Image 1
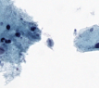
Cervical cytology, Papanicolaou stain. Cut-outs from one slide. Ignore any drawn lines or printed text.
Seen here: Trichomonas vaginalis (category: organism).
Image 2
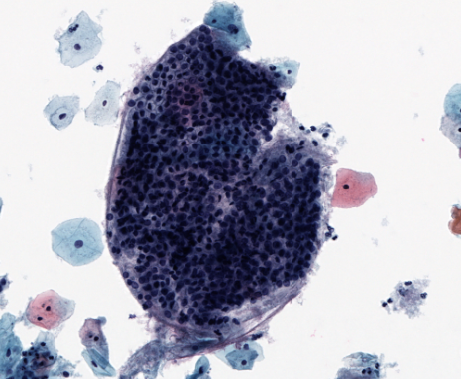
Seen here: endocervical cell(s) (category: normal cellular component).
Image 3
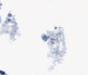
Trichomonas vaginalis.
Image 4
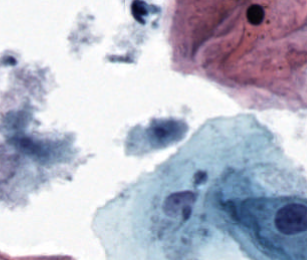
Interpretation: Trichomonas vaginalis.
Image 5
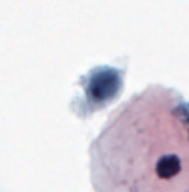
Seen here: Trichomonas vaginalis (category: organism).
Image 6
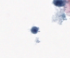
The finding here is Trichomonas vaginalis.